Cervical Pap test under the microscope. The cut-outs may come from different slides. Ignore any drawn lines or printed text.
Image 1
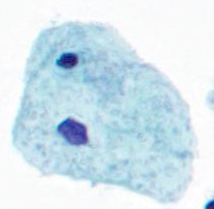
Finding: intermediate squamous cell(s)
Category: normal cellular component
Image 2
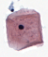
Finding: superficial squamous cell(s)
Category: normal cellular component
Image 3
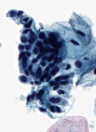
Finding: endocervical glandular cell(s)
Category: normal cellular component
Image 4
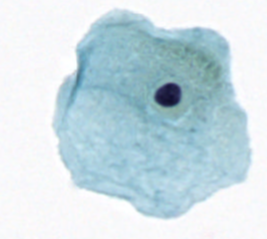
Finding: intermediate squamous cell(s)
Category: normal cellular component
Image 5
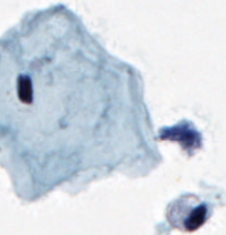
Finding: superficial squamous cell(s)
Category: normal cellular component
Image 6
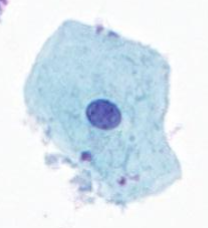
Finding: intermediate squamous cell(s)
Category: normal cellular component
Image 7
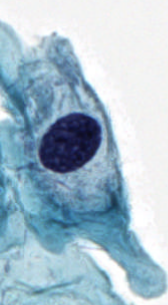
Finding: LSIL
Category: epithelial cell abnormality, squamous
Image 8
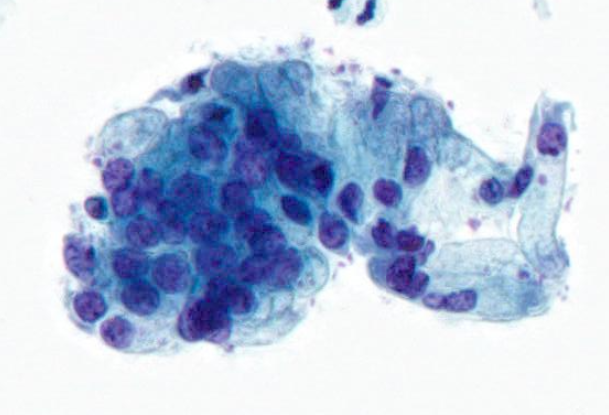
Finding: endocervical glandular cell(s)
Category: normal cellular component